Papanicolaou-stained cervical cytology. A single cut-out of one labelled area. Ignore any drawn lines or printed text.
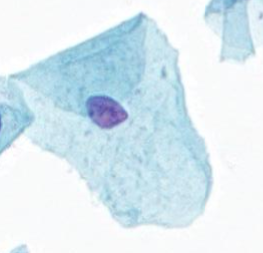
Interpretation: intermediate squamous cell(s).